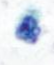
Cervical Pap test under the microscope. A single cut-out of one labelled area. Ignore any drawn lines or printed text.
Finding: polymorphonuclear neutrophil(s)